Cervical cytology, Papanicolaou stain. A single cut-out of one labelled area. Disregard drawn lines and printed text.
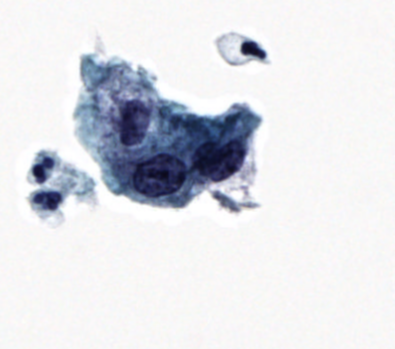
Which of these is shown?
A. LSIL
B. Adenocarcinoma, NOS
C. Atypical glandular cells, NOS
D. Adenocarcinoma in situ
A. LSIL